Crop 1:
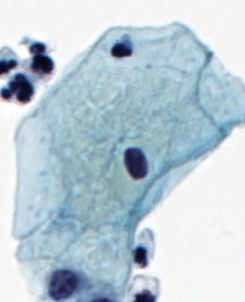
Papanicolaou-stained cervical cytology.
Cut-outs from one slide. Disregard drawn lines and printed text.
Finding: superficial squamous cell(s)
Category: normal cellular component
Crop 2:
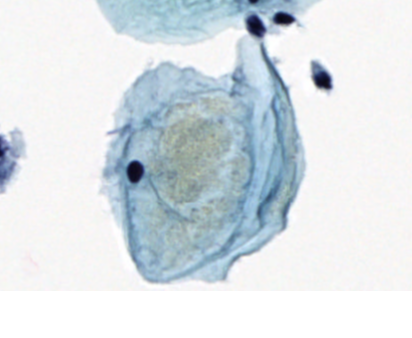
Finding: superficial squamous cell(s)
Category: normal cellular component